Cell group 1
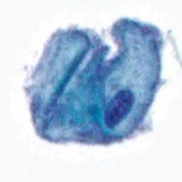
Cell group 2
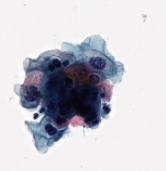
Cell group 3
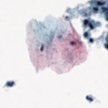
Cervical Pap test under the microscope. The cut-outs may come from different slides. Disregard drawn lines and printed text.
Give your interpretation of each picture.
Cell group 1: Gardnerella vaginalis
Cell group 2: low-grade squamous intraepithelial lesion (LSIL)
Cell group 3: superficial squamous cell(s)